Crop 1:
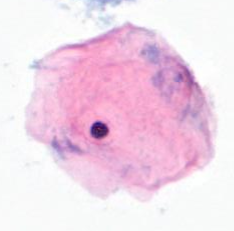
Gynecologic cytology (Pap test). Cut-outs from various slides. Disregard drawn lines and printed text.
Interpretation: superficial squamous cell(s).
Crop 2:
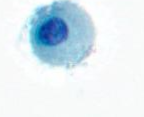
Read as parabasal cell(s).
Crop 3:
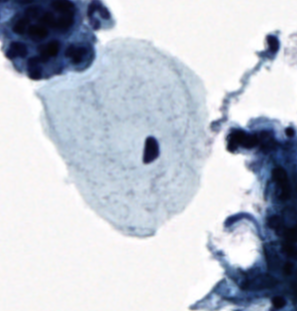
Superficial squamous cell(s). Category: normal cellular component.